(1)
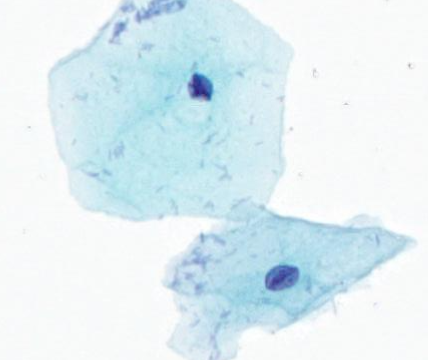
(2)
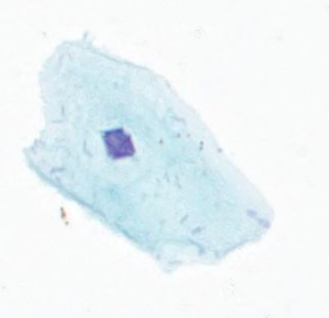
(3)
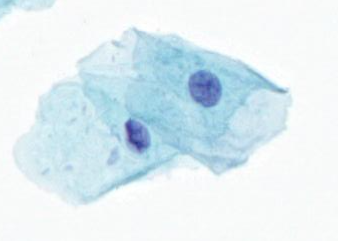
Cervical cytology, Papanicolaou stain.
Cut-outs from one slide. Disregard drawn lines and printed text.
Image 1: intermediate squamous cell(s)
Image 2: intermediate squamous cell(s)
Image 3: intermediate squamous cell(s)